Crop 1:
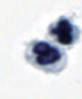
Gynecologic cytology (Pap test).
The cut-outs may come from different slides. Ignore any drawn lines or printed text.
This shows neutrophil(s).
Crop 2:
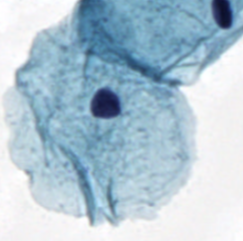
Read as intermediate squamous cell(s).
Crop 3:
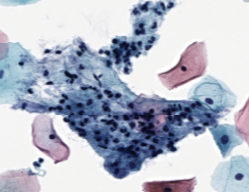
Neutrophil(s).
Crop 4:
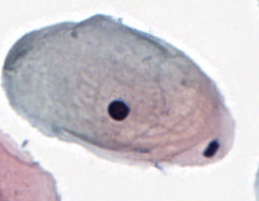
The finding here is superficial squamous cell(s).
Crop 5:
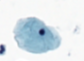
The finding here is superficial squamous cell(s).